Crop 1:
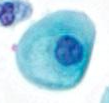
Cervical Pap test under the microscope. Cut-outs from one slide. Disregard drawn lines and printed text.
Finding: parabasal cell(s)
Category: normal cellular component
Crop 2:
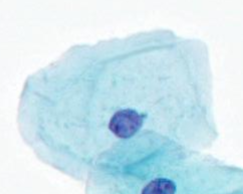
Finding: intermediate squamous cell(s)
Category: normal cellular component
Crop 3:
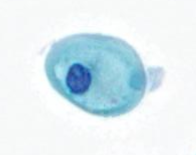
Finding: parabasal cell(s)
Category: normal cellular component
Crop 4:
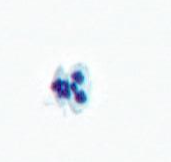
Finding: neutrophil(s)
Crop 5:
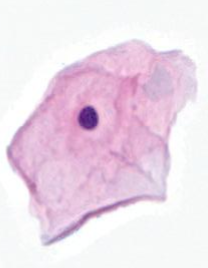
Finding: superficial squamous cell(s)
Category: normal cellular component